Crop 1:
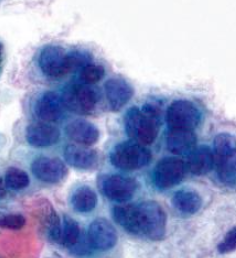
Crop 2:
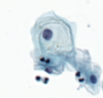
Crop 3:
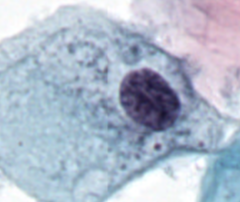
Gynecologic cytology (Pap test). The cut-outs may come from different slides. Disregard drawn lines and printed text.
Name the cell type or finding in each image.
Crop 1: endocervical cell(s)
Crop 2: intermediate squamous cell(s)
Crop 3: LSIL